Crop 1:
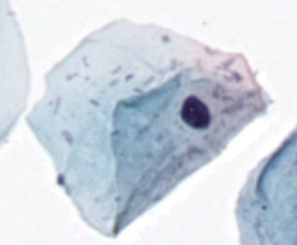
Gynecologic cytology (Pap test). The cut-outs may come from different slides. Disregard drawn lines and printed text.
Interpretation: superficial squamous cell(s).
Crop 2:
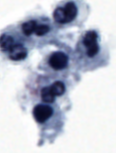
Interpretation: neutrophil(s).
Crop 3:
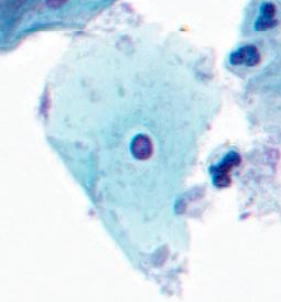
This shows superficial squamous cell(s).
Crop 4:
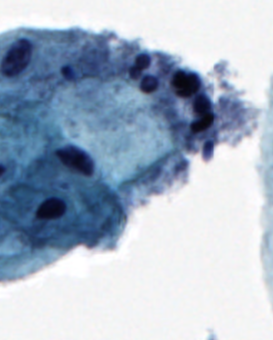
The finding here is Gardnerella vaginalis.
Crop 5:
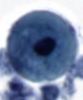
Seen here: parabasal cell(s) (category: normal cellular component).
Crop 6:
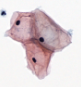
Interpretation: superficial squamous cell(s).